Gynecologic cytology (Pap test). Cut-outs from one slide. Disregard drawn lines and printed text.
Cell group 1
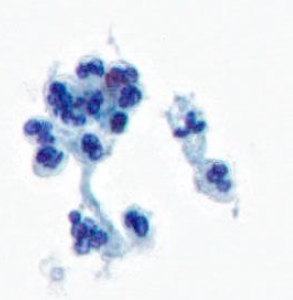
Finding: polymorphonuclear neutrophil(s)
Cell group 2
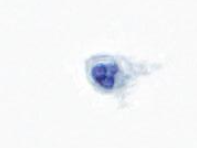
Finding: polymorphonuclear neutrophil(s)
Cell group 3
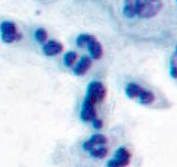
Finding: polymorphonuclear neutrophil(s)
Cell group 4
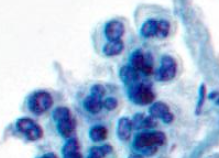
Finding: polymorphonuclear neutrophil(s)
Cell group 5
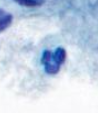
Finding: polymorphonuclear neutrophil(s)